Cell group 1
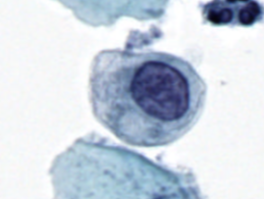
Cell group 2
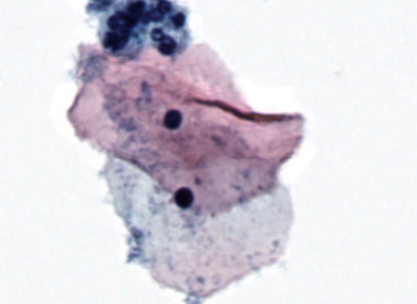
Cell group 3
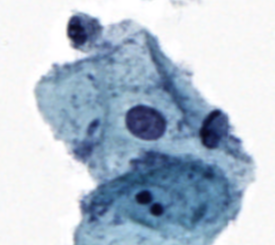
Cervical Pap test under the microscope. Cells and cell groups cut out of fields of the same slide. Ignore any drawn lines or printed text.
Cell group 1: ASC-US
Cell group 2: Gardnerella vaginalis
Cell group 3: intermediate squamous cell(s)